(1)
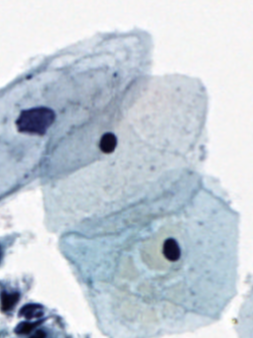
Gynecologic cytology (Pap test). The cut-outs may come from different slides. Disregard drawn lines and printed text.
The finding here is superficial squamous cell(s).
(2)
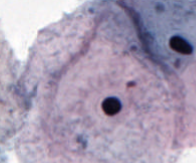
Interpretation: superficial squamous cell(s).
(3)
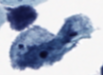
Gardnerella vaginalis (shift in flora suggestive of bacterial vaginosis).
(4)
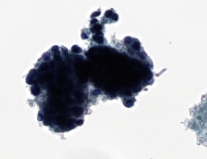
High-grade squamous intraepithelial lesion (HSIL).
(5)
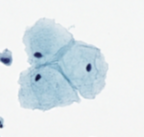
Superficial squamous cell(s).
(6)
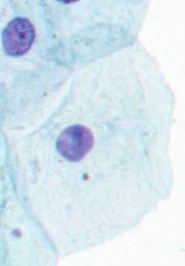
This shows intermediate squamous cell(s).
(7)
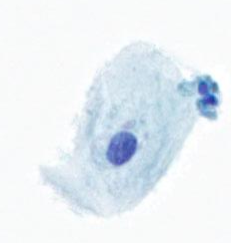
Intermediate squamous cell(s). Category: normal cellular component.
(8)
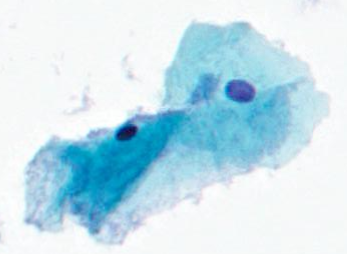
This shows intermediate squamous cell(s).